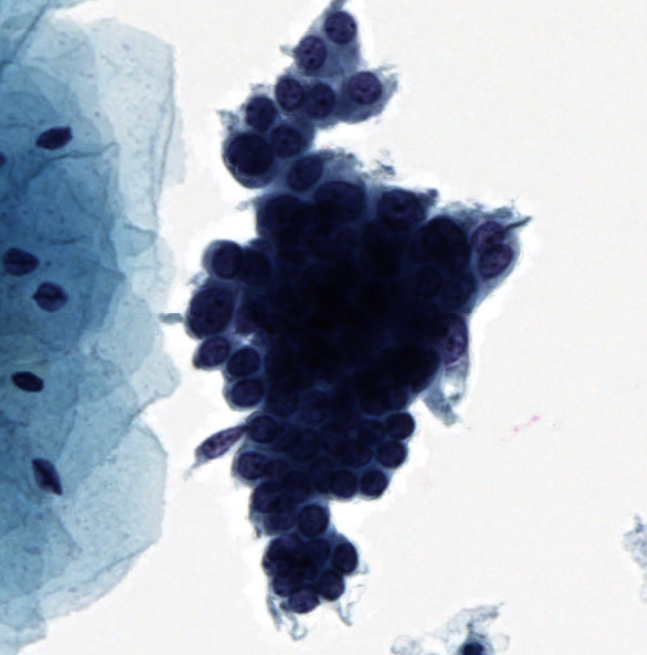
Cervical cytology, Papanicolaou stain.
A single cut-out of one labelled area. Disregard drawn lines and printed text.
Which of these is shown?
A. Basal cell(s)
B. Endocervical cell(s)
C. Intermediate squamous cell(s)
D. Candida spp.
B. Endocervical cell(s)